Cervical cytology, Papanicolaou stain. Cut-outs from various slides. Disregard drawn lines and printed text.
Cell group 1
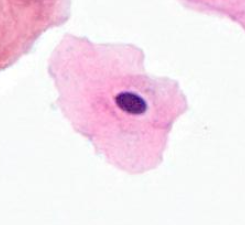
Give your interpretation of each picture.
Read as intermediate squamous cell(s).
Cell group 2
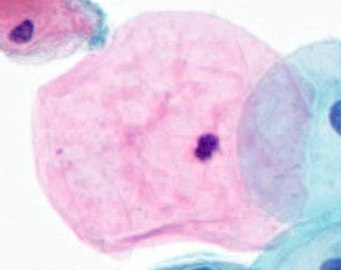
Interpretation: superficial squamous cell(s).
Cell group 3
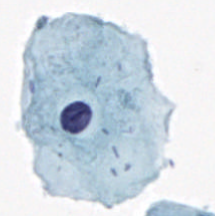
Interpretation: intermediate squamous cell(s).
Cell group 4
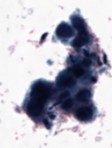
This shows HSV-infected cell(s).
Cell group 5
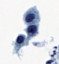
The finding here is atypical squamous cells, cannot exclude HSIL (ASC-H).
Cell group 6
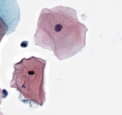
The finding here is superficial squamous cell(s).
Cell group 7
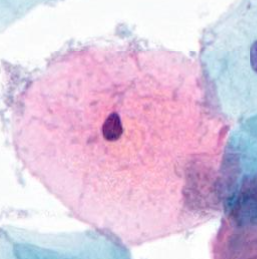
Superficial squamous cell(s).
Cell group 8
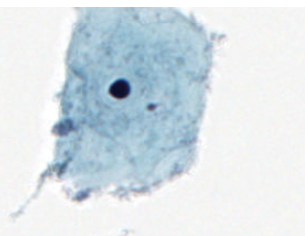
Interpretation: superficial squamous cell(s).